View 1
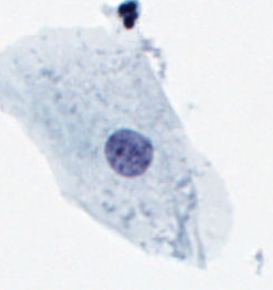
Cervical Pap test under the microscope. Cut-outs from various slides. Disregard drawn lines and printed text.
Intermediate squamous cell(s).
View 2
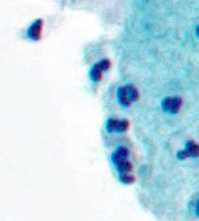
This shows polymorphonuclear neutrophil(s).
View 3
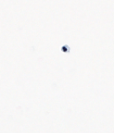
Interpretation: polymorphonuclear neutrophil(s).
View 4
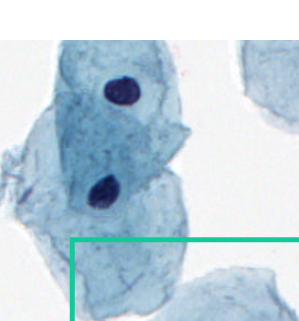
Interpretation: intermediate squamous cell(s).